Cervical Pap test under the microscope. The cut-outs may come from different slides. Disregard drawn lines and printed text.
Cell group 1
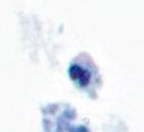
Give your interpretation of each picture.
Read as neutrophil(s).
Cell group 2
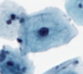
Read as intermediate squamous cell(s).